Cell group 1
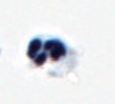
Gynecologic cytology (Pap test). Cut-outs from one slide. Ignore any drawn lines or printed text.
Read as polymorphonuclear neutrophil(s).
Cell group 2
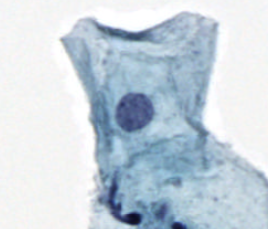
Seen here: intermediate squamous cell(s) (category: normal cellular component).
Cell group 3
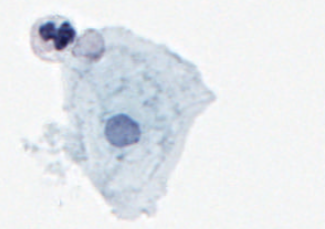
Intermediate squamous cell(s).
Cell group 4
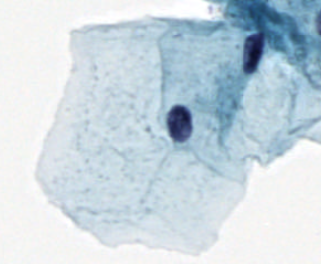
Intermediate squamous cell(s). Category: normal cellular component.
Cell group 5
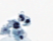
Interpretation: polymorphonuclear neutrophil(s).